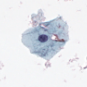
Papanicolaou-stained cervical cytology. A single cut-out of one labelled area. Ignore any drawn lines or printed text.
Interpretation: intermediate squamous cell(s).